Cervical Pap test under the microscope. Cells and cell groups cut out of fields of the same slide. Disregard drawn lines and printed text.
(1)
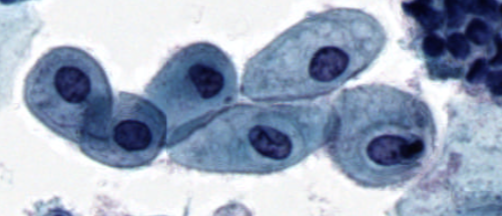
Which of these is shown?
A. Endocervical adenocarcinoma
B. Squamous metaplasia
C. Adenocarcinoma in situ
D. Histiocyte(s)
B. Squamous metaplasia
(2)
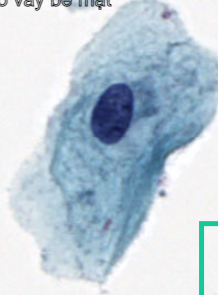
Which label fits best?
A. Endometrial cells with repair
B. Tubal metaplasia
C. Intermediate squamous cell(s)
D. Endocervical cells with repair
C. Intermediate squamous cell(s)